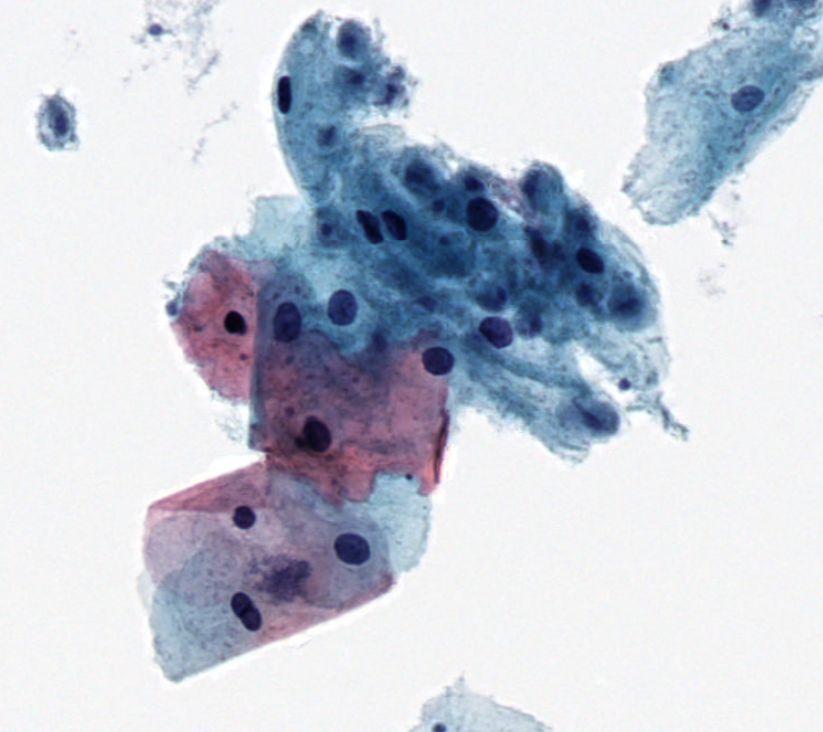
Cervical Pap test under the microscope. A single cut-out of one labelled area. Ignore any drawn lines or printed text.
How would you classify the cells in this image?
The finding here is Gardnerella vaginalis (shift in flora suggestive of bacterial vaginosis).